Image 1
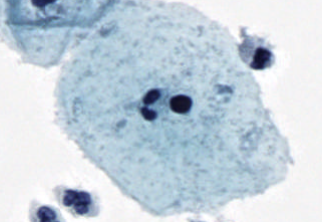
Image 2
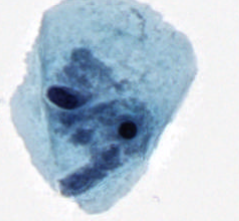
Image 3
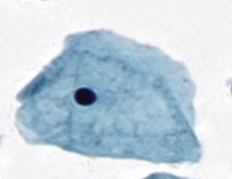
Papanicolaou-stained cervical cytology.
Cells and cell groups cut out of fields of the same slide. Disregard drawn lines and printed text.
Image 1: superficial squamous cell(s)
Image 2: superficial squamous cell(s)
Image 3: superficial squamous cell(s)